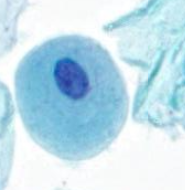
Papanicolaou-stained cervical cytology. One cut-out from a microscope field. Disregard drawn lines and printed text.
This shows squamous metaplasia.